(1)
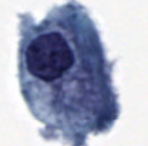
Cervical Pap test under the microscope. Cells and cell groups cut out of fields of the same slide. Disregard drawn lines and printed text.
Low-grade squamous intraepithelial lesion (LSIL).
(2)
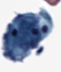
Interpretation: Gardnerella vaginalis.
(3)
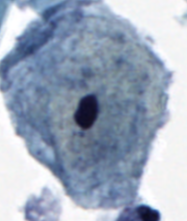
The finding here is superficial squamous cell(s).
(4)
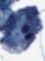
Interpretation: Gardnerella vaginalis.
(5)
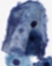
This shows Gardnerella vaginalis.